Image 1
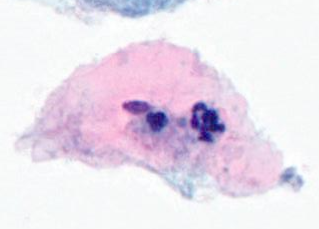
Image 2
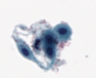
Cervical cytology, Papanicolaou stain.
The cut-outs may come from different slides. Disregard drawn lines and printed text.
Image 1: superficial squamous cell(s)
Image 2: squamous metaplasia